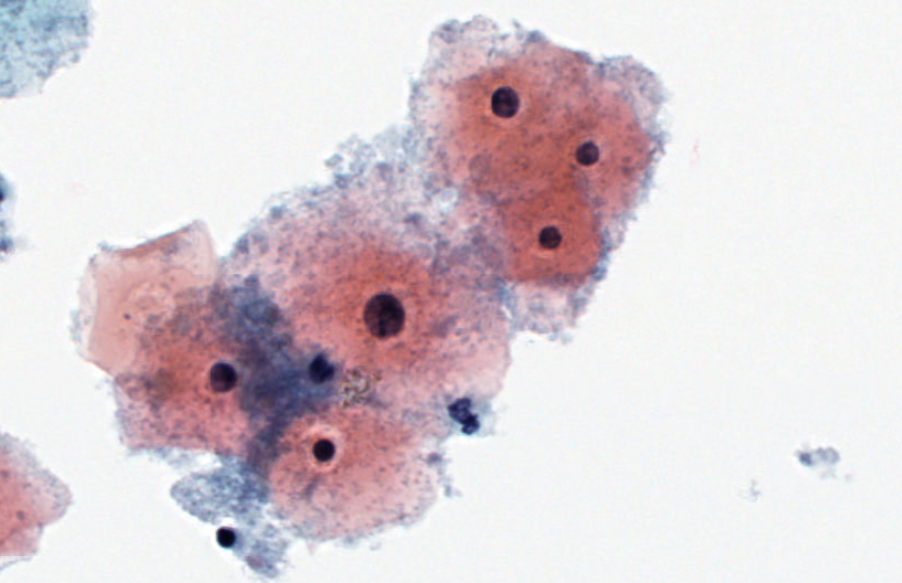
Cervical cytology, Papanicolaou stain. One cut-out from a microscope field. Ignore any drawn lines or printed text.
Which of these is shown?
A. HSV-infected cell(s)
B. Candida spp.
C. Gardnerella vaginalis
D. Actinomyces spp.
C. Gardnerella vaginalis